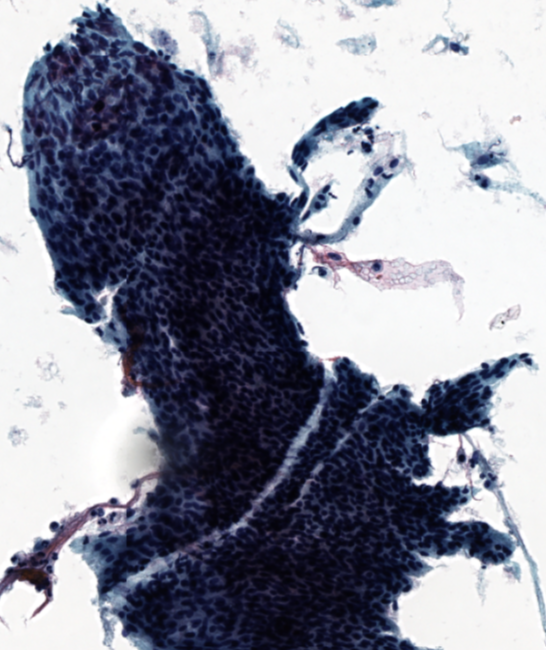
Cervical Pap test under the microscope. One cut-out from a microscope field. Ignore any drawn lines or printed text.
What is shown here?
Read as basal cell(s).